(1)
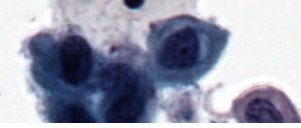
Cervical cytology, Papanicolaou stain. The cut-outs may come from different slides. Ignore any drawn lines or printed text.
{"finding": "HSIL", "category": "epithelial cell abnormality, squamous"}
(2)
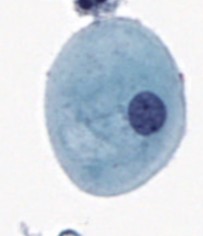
{"finding": "squamous metaplasia", "category": "non-neoplastic finding"}
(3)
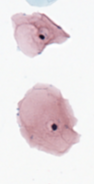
{"finding": "superficial squamous cell(s)", "category": "normal cellular component"}
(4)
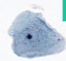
{"finding": "superficial squamous cell(s)", "category": "normal cellular component"}